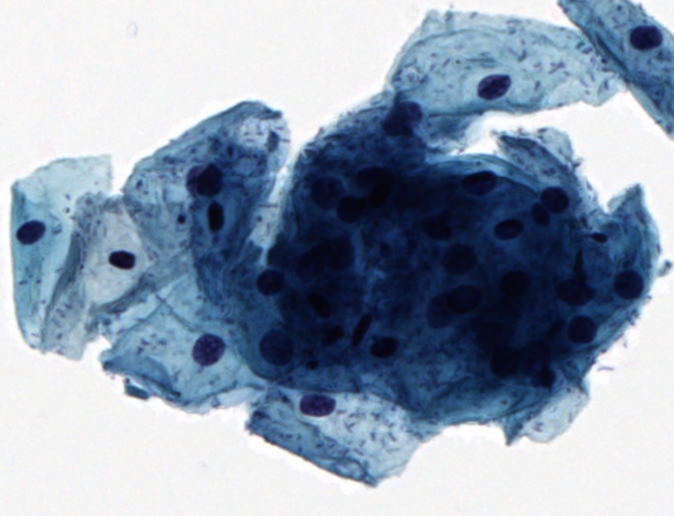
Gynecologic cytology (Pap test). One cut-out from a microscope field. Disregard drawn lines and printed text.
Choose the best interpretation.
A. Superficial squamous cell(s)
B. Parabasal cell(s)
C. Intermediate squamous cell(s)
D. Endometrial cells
C. Intermediate squamous cell(s)